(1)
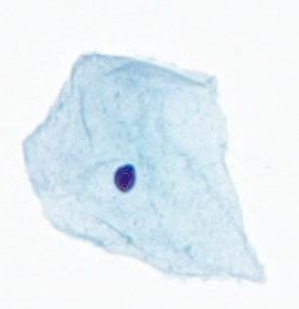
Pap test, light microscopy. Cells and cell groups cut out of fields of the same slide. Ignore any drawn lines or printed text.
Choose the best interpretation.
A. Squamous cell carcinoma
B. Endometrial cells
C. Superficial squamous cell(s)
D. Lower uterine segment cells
C. Superficial squamous cell(s)
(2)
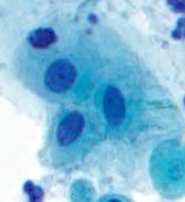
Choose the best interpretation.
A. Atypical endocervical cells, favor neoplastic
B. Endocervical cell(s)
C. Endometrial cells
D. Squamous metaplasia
D. Squamous metaplasia